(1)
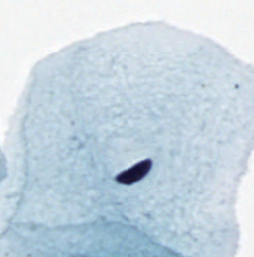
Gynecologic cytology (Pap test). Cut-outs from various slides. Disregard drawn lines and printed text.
Finding: superficial squamous cell(s)
Category: normal cellular component
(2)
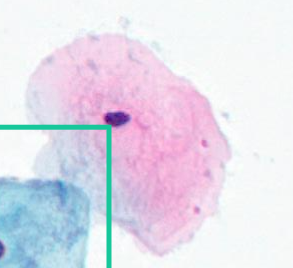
Finding: superficial squamous cell(s)
Category: normal cellular component
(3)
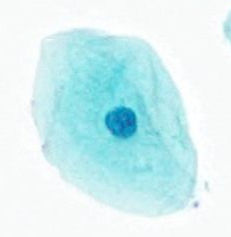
Finding: intermediate squamous cell(s)
Category: normal cellular component